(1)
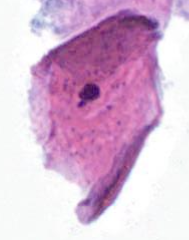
Pap test, light microscopy.
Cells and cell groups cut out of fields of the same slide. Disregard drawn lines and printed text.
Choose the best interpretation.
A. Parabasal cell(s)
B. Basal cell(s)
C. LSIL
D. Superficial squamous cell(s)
D. Superficial squamous cell(s)
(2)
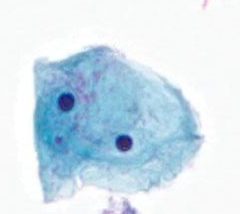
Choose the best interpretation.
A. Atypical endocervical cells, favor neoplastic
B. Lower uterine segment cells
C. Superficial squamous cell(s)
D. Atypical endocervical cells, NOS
C. Superficial squamous cell(s)